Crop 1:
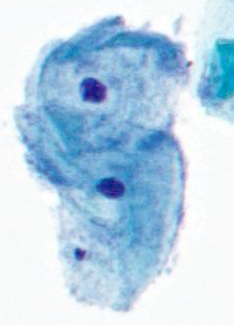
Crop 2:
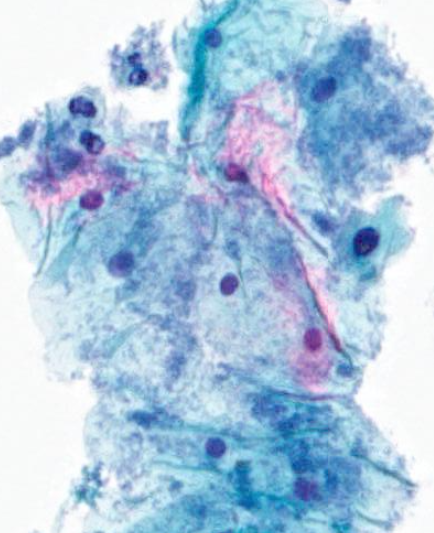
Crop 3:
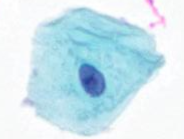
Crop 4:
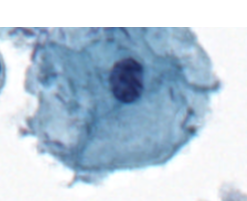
Papanicolaou-stained cervical cytology.
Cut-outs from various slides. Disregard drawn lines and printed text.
Crop 1: Gardnerella vaginalis (shift in flora suggestive of bacterial vaginosis)
Crop 2: basal cell(s)
Crop 3: intermediate squamous cell(s)
Crop 4: intermediate squamous cell(s)